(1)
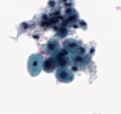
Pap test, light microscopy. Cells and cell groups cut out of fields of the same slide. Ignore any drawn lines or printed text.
Seen here: parabasal cell(s) (category: normal cellular component).
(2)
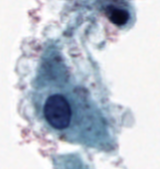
This shows intermediate squamous cell(s).
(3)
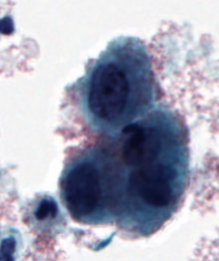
Read as squamous metaplasia.